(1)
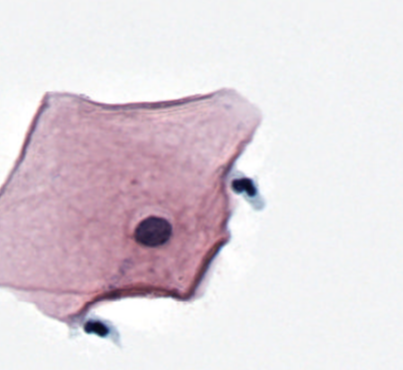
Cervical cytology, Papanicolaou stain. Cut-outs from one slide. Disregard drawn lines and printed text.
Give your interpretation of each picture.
The finding here is superficial squamous cell(s).
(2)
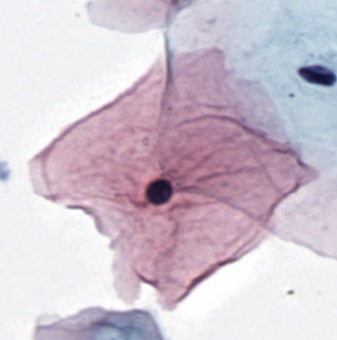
The finding here is superficial squamous cell(s).
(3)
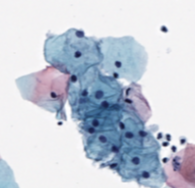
Intermediate squamous cell(s).